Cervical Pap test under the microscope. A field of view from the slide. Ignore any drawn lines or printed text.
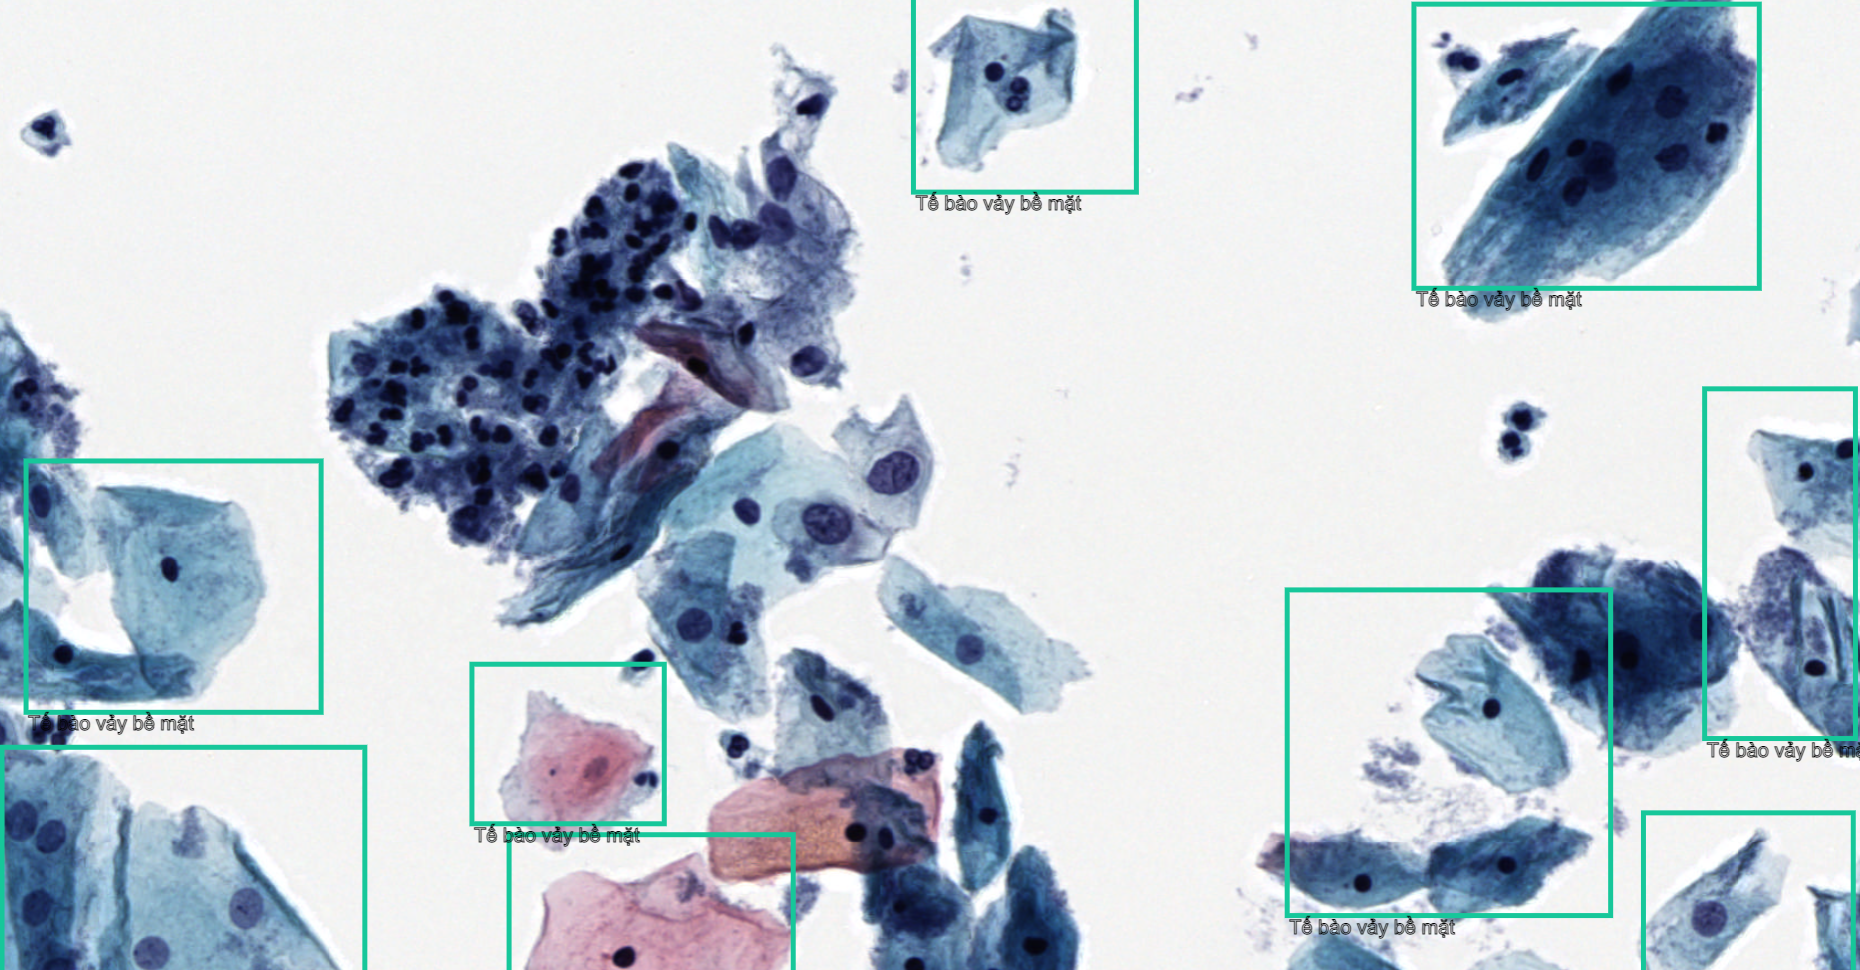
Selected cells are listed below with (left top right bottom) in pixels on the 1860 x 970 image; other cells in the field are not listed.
1. Intermediate squamous cell(s): (2 747 365 970)
2. Superficial squamous cell(s): (26 461 321 712)
3. Superficial squamous cell(s): (472 664 664 824)
4. Superficial squamous cell(s): (509 835 793 970)
5. Intermediate squamous cell(s): (664 81 865 391)
6. Superficial squamous cell(s): (754 690 1095 940)
7. Intermediate squamous cell(s): (878 561 1069 704)
8. Superficial squamous cell(s): (913 0 1136 192)
9. Superficial squamous cell(s): (1287 590 1611 916)
10. Superficial squamous cell(s): (1414 4 1759 288)
11. Intermediate squamous cell(s): (1643 813 1853 970)
12. Superficial squamous cell(s): (1705 389 1855 739)